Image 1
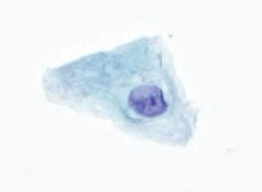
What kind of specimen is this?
Cervical Pap test under the microscope.
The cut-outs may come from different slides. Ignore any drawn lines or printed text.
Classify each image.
This shows ASC-US.
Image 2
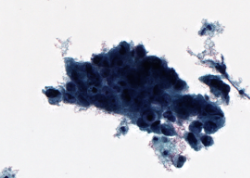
The finding here is atypical endocervical cells, favor neoplastic.